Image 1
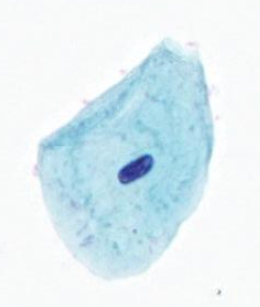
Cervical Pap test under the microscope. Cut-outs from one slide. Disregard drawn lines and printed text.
{"finding": "superficial squamous cell(s)", "category": "normal cellular component"}
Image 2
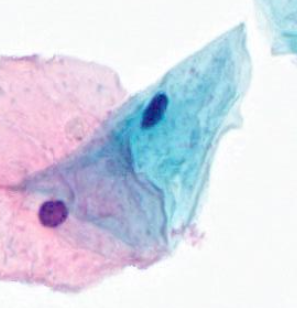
{"finding": "superficial squamous cell(s)", "category": "normal cellular component"}
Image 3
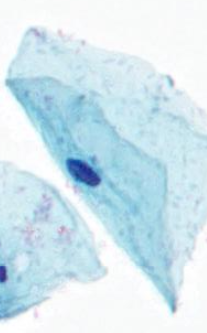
{"finding": "superficial squamous cell(s)", "category": "normal cellular component"}
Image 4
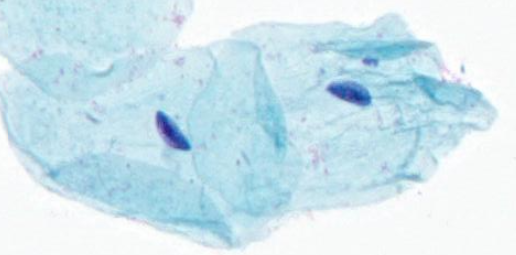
{"finding": "superficial squamous cell(s)", "category": "normal cellular component"}
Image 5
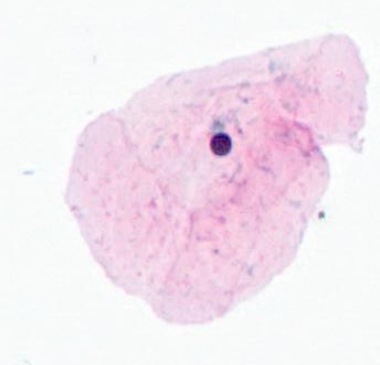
{"finding": "superficial squamous cell(s)", "category": "normal cellular component"}